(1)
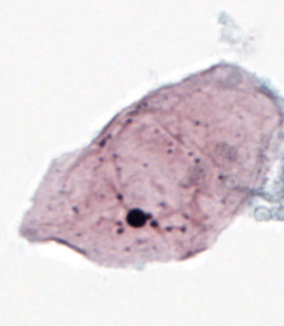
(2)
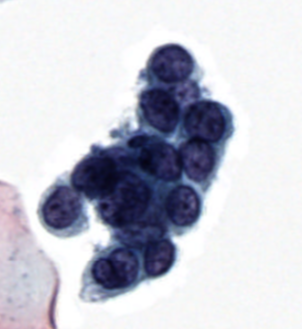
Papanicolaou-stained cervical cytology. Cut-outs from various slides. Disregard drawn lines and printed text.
Image 1: superficial squamous cell(s)
Image 2: high-grade squamous intraepithelial lesion (HSIL)